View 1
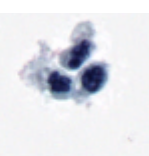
Cervical cytology, Papanicolaou stain.
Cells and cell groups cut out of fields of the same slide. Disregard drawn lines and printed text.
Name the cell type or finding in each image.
Read as polymorphonuclear neutrophil(s).
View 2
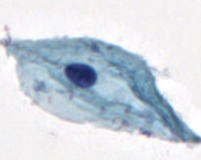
Intermediate squamous cell(s). Category: normal cellular component.
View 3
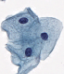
Seen here: intermediate squamous cell(s) (category: normal cellular component).
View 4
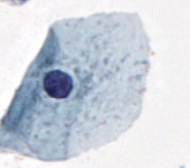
Intermediate squamous cell(s). Category: normal cellular component.
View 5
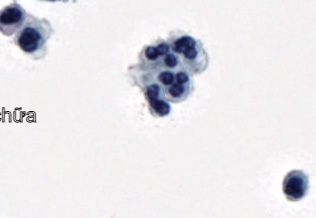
Interpretation: polymorphonuclear neutrophil(s).